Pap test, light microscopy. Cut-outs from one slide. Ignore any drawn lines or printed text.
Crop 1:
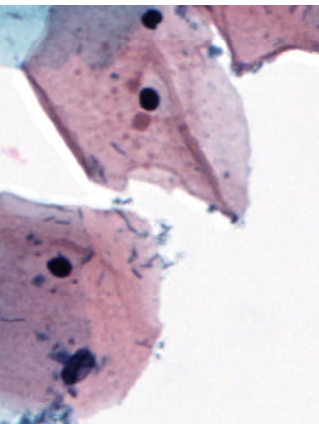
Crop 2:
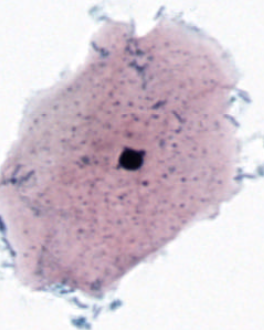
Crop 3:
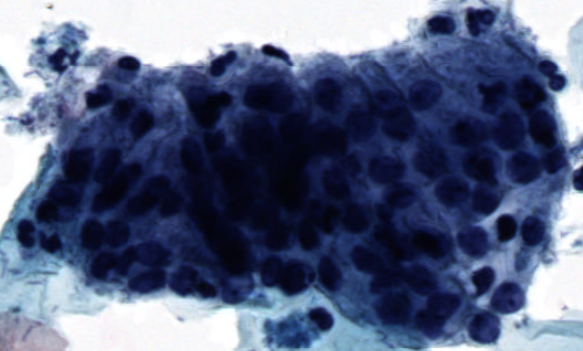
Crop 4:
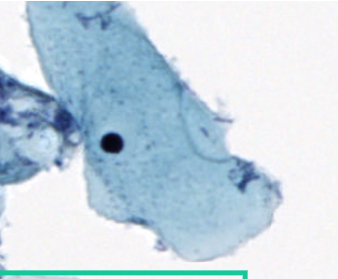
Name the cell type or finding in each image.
Crop 1: superficial squamous cell(s)
Crop 2: superficial squamous cell(s)
Crop 3: endocervical glandular cell(s)
Crop 4: superficial squamous cell(s)